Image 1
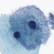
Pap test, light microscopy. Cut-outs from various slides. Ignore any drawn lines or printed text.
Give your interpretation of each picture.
Gardnerella vaginalis (shift in flora suggestive of bacterial vaginosis).
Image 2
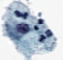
The finding here is squamous cell(s) with repair.
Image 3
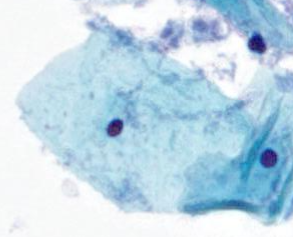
This shows superficial squamous cell(s).
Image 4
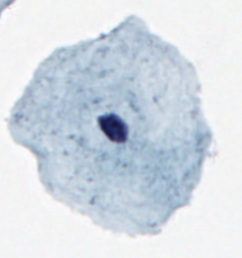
Interpretation: superficial squamous cell(s).